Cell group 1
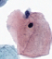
Cervical cytology, Papanicolaou stain.
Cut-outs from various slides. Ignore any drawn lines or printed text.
Superficial squamous cell(s).
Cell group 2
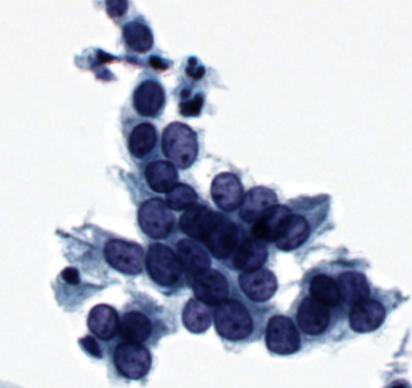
The finding here is HSIL.
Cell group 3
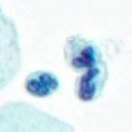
Neutrophil(s).
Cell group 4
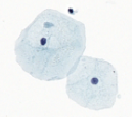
Superficial squamous cell(s).